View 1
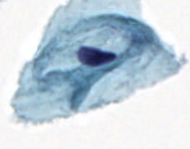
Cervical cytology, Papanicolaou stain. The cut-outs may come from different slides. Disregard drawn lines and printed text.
Finding: intermediate squamous cell(s)
Category: normal cellular component
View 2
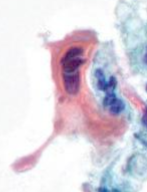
Finding: squamous cell carcinoma (SCC)
Category: epithelial cell abnormality, squamous
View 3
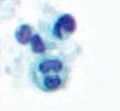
Finding: neutrophil(s)